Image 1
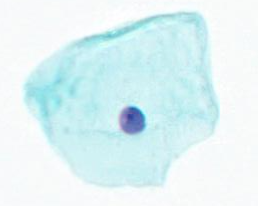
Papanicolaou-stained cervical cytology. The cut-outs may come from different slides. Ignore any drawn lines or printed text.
Finding: superficial squamous cell(s)
Category: normal cellular component
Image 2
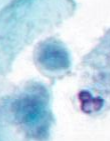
Finding: Trichomonas vaginalis
Category: organism
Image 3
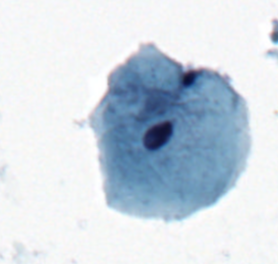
Finding: superficial squamous cell(s)
Category: normal cellular component